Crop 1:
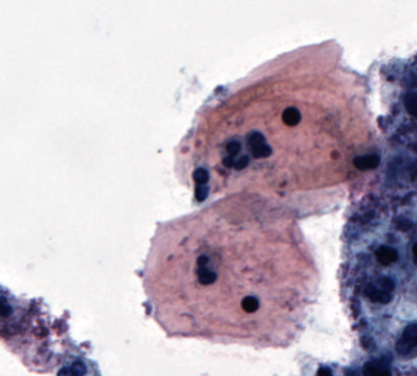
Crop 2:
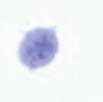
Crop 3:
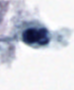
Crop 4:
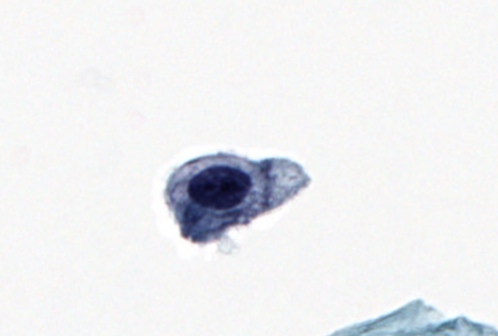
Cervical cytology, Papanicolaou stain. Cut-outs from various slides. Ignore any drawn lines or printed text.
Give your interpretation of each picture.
Crop 1: superficial squamous cell(s)
Crop 2: lymphocyte(s)
Crop 3: neutrophil(s)
Crop 4: low-grade squamous intraepithelial lesion (LSIL)